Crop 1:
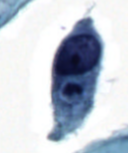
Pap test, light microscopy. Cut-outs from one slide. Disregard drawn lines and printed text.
Atypical glandular cells, favor neoplastic (AGC-FN). Category: epithelial cell abnormality, glandular.
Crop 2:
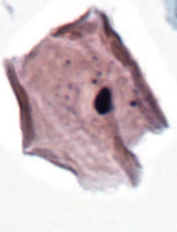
Superficial squamous cell(s).
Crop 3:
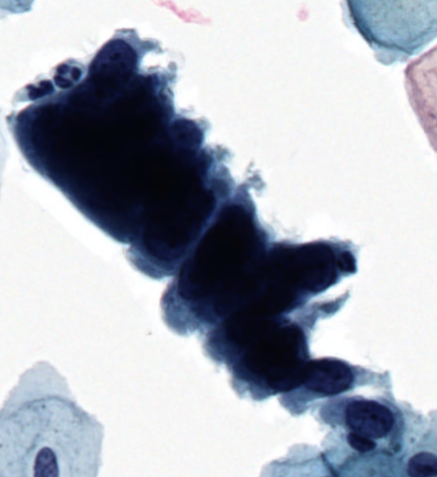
This shows atypical glandular cells, favor neoplastic (AGC-FN).
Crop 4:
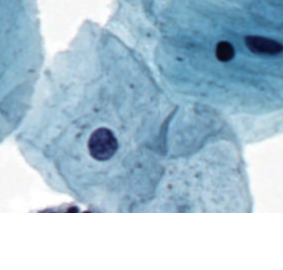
Read as intermediate squamous cell(s).
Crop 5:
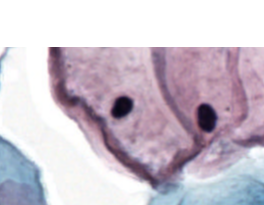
Interpretation: superficial squamous cell(s).